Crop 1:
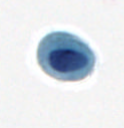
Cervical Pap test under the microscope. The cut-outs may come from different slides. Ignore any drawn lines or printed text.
{"finding": "parabasal cell(s)", "category": "normal cellular component"}
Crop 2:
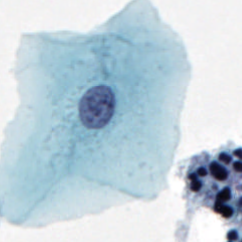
{"finding": "intermediate squamous cell(s)", "category": "normal cellular component"}
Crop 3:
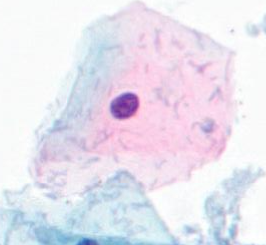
{"finding": "superficial squamous cell(s)", "category": "normal cellular component"}
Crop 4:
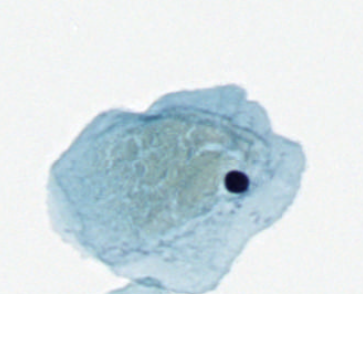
{"finding": "superficial squamous cell(s)", "category": "normal cellular component"}
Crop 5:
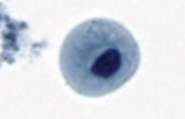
{"finding": "squamous metaplasia", "category": "non-neoplastic finding"}